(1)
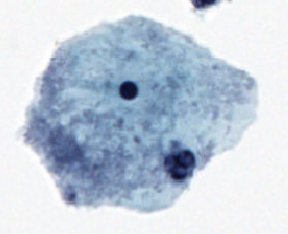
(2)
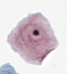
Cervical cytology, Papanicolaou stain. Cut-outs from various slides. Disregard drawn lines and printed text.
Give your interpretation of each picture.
Image 1: Gardnerella vaginalis (shift in flora suggestive of bacterial vaginosis)
Image 2: superficial squamous cell(s)